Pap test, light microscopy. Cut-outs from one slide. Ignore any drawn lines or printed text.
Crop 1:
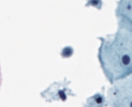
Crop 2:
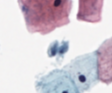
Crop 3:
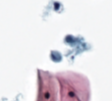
{"crop_1": "Trichomonas vaginalis", "crop_2": "Trichomonas vaginalis", "crop_3": "Trichomonas vaginalis"}